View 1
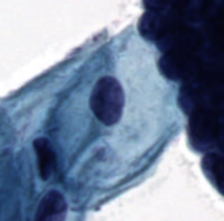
Pap test, light microscopy.
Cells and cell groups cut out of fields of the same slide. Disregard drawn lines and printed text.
Seen here: intermediate squamous cell(s) (category: normal cellular component).
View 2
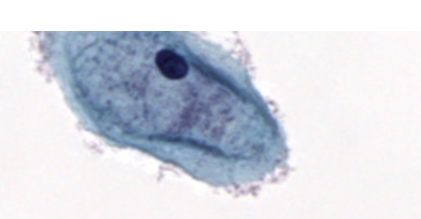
Intermediate squamous cell(s).
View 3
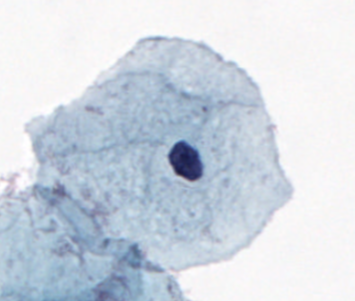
Read as intermediate squamous cell(s).
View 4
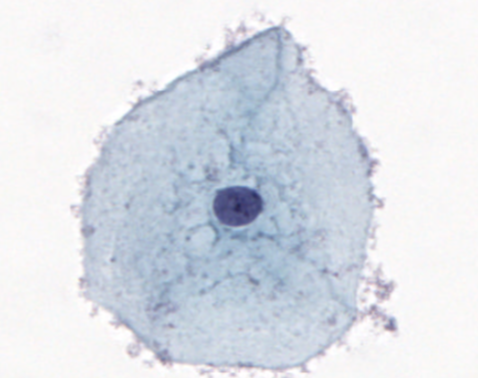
Interpretation: intermediate squamous cell(s).
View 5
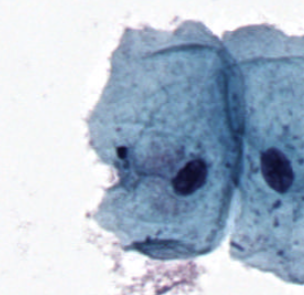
Interpretation: intermediate squamous cell(s).
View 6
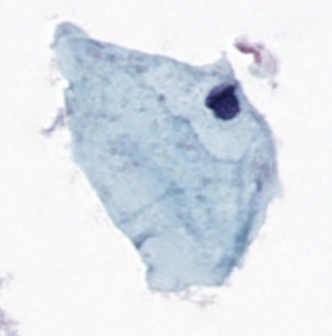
Seen here: superficial squamous cell(s) (category: normal cellular component).